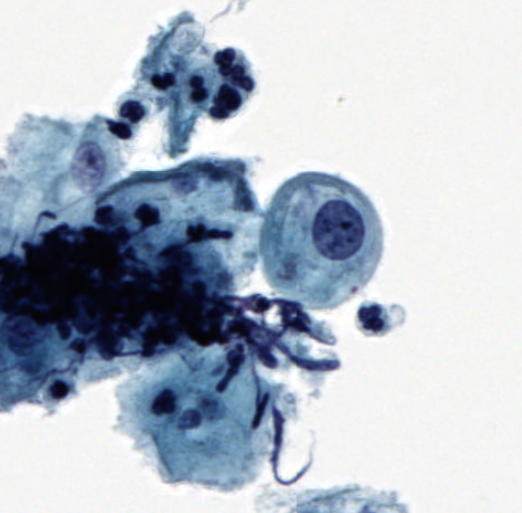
Cervical cytology, Papanicolaou stain.
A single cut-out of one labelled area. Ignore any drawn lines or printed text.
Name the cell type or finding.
Read as parabasal cell(s).